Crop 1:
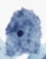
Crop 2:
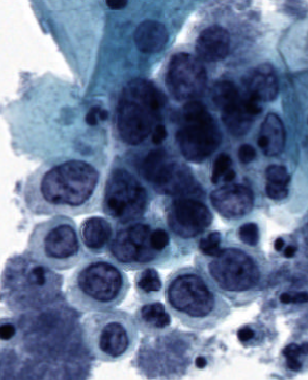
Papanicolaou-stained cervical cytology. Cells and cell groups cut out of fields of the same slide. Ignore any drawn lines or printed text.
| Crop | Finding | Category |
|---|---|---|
| 1 | Gardnerella vaginalis | organism |
| 2 | HSIL | epithelial cell abnormality, squamous |